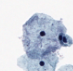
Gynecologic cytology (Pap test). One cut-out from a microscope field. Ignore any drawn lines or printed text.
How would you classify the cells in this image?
The finding here is Gardnerella vaginalis (shift in flora suggestive of bacterial vaginosis).